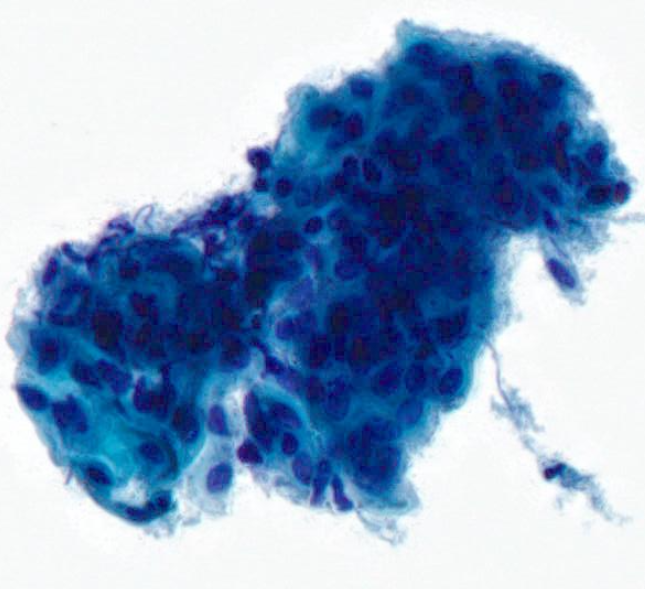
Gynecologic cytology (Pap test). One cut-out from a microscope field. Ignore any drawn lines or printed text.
Parabasal cell(s). Category: normal cellular component.